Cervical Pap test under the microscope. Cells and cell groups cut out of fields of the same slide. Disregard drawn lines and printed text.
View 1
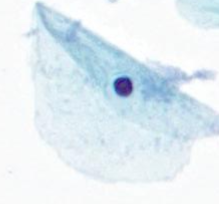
{"finding": "superficial squamous cell(s)", "category": "normal cellular component"}
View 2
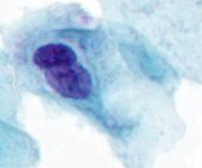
{"finding": "LSIL", "category": "epithelial cell abnormality, squamous"}
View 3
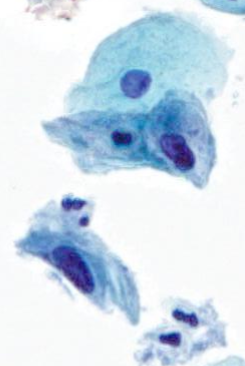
{"finding": "LSIL", "category": "epithelial cell abnormality, squamous"}
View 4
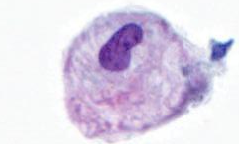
{"finding": "ASC-US", "category": "epithelial cell abnormality, squamous"}
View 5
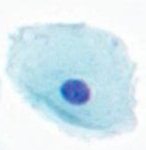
{"finding": "intermediate squamous cell(s)", "category": "normal cellular component"}